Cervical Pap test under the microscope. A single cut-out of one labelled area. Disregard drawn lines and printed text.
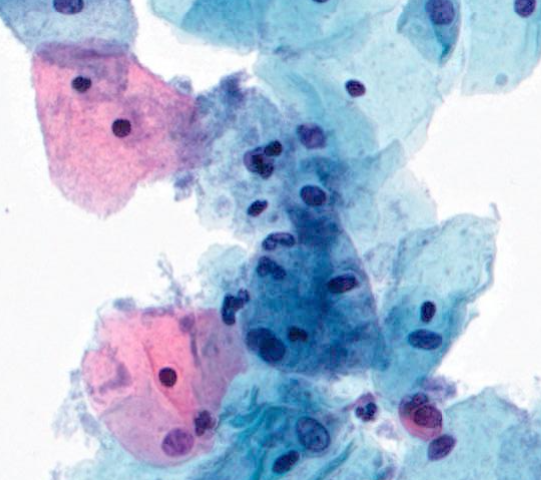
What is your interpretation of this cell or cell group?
Interpretation: Gardnerella vaginalis.